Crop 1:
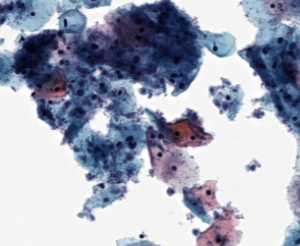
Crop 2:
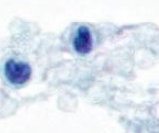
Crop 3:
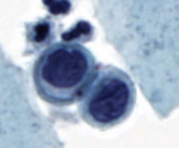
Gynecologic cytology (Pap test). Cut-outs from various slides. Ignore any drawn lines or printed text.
Crop 1: Gardnerella vaginalis
Crop 2: polymorphonuclear neutrophil(s)
Crop 3: ASC-H